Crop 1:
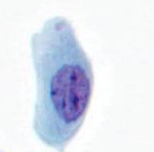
Papanicolaou-stained cervical cytology.
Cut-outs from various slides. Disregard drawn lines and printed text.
Finding: ASC-US
Category: epithelial cell abnormality, squamous
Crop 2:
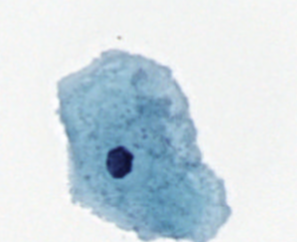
Finding: intermediate squamous cell(s)
Category: normal cellular component
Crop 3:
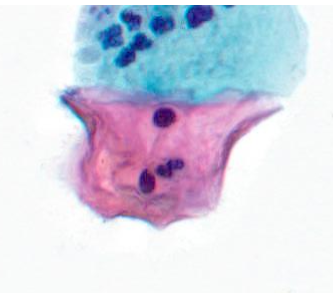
Finding: superficial squamous cell(s)
Category: normal cellular component
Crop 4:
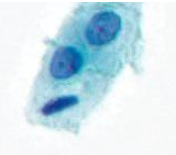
Finding: squamous metaplasia
Category: non-neoplastic finding
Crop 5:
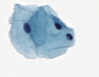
Finding: intermediate squamous cell(s)
Category: normal cellular component
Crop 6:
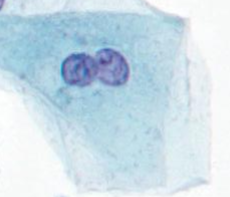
Finding: intermediate squamous cell(s)
Category: normal cellular component